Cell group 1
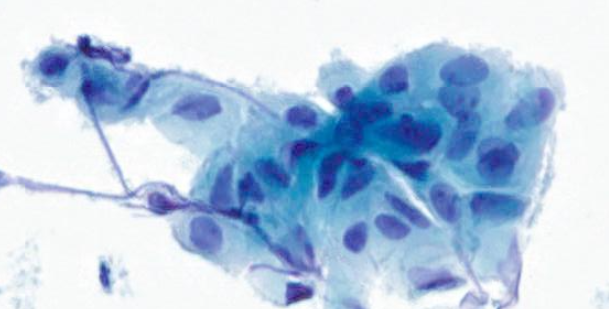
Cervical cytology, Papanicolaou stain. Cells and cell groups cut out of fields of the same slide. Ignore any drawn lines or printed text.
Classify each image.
Interpretation: parabasal cell(s).
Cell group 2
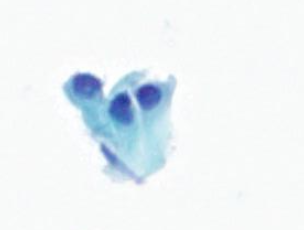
Read as endocervical cell(s).
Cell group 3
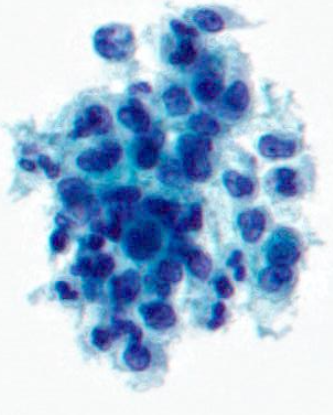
The finding here is parabasal cell(s).
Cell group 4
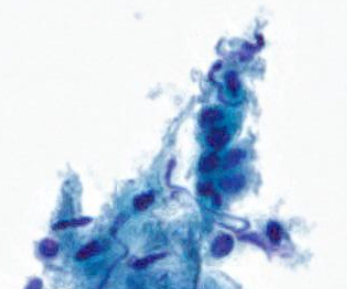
Parabasal cell(s).
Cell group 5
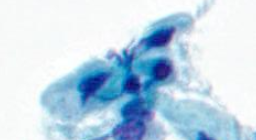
The finding here is parabasal cell(s).